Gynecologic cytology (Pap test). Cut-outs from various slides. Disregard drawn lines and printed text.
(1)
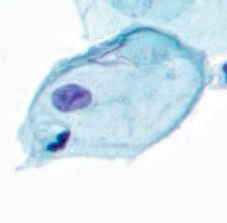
Atypical squamous cells of undetermined significance (ASC-US). Category: epithelial cell abnormality, squamous.
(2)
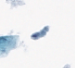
Interpretation: Trichomonas vaginalis.
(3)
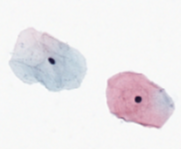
Interpretation: superficial squamous cell(s).